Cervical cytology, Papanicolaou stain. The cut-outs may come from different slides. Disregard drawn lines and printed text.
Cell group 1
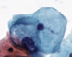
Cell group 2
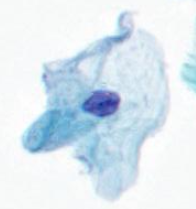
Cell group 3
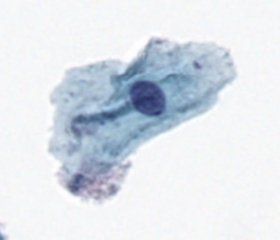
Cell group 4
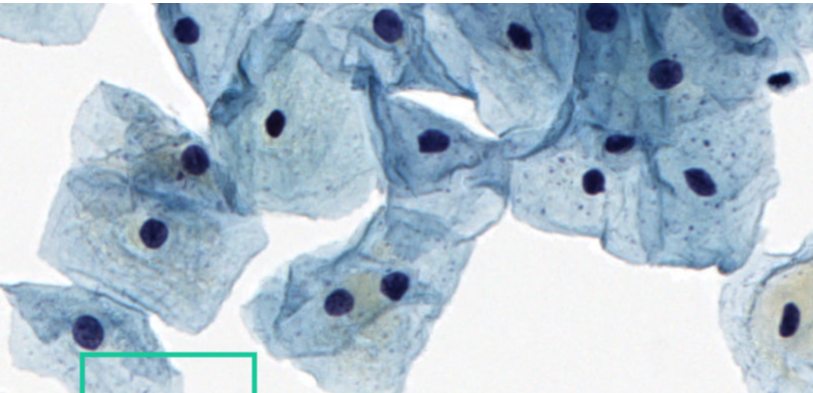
Cell group 1: LSIL
Cell group 2: intermediate squamous cell(s)
Cell group 3: intermediate squamous cell(s)
Cell group 4: intermediate squamous cell(s)